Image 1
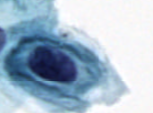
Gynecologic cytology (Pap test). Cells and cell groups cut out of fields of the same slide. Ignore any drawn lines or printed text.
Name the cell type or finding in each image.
Interpretation: atypical squamous cells of undetermined significance (ASC-US).
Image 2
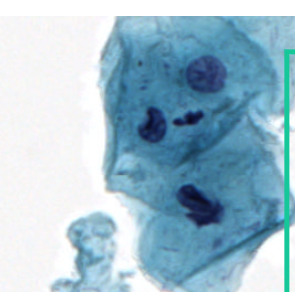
Seen here: intermediate squamous cell(s) (category: normal cellular component).
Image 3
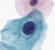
This shows atypical squamous cells of undetermined significance (ASC-US).
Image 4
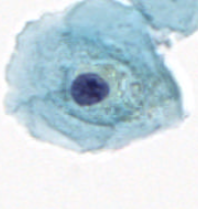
Seen here: intermediate squamous cell(s) (category: normal cellular component).